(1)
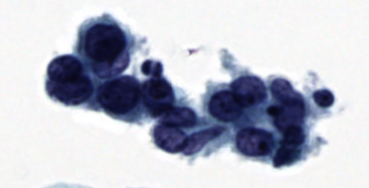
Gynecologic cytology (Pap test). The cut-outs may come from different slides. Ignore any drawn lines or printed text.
This shows high-grade squamous intraepithelial lesion (HSIL).
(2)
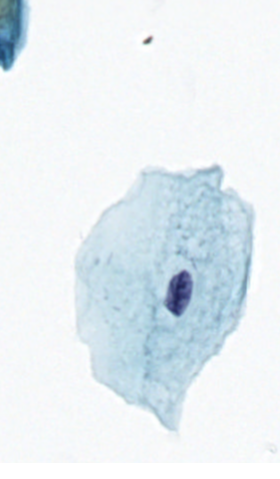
Seen here: intermediate squamous cell(s) (category: normal cellular component).
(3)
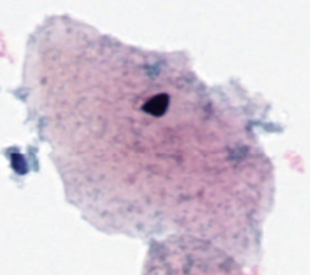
Seen here: Gardnerella vaginalis (shift in flora suggestive of bacterial vaginosis) (category: organism).
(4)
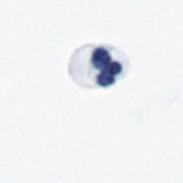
Read as polymorphonuclear neutrophil(s).
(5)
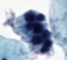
Endocervical cell(s).